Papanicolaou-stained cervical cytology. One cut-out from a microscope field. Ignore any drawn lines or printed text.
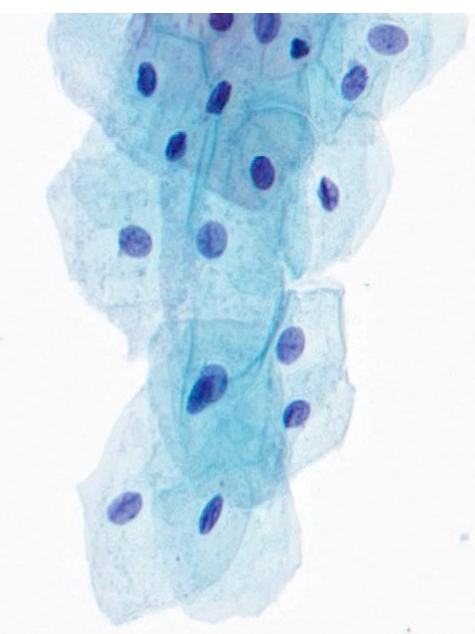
This shows intermediate squamous cell(s).